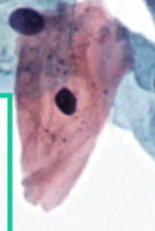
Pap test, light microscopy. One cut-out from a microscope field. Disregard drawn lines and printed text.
Finding: superficial squamous cell(s)
Category: normal cellular component